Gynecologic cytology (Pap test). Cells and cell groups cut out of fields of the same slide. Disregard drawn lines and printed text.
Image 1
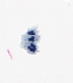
{"finding": "neutrophil(s)"}
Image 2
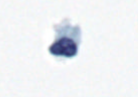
{"finding": "neutrophil(s)"}
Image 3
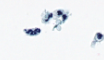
{"finding": "neutrophil(s)"}
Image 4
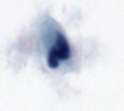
{"finding": "neutrophil(s)"}